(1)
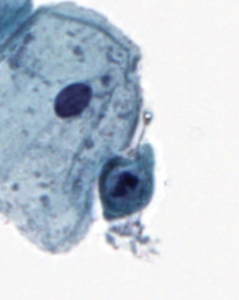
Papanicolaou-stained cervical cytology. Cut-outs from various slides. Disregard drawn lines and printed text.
{"finding": "intermediate squamous cell(s)", "category": "normal cellular component"}
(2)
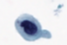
{"finding": "ASC-H", "category": "epithelial cell abnormality, squamous"}
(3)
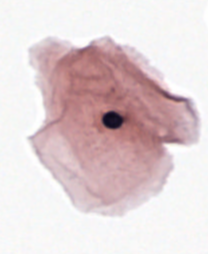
{"finding": "superficial squamous cell(s)", "category": "normal cellular component"}